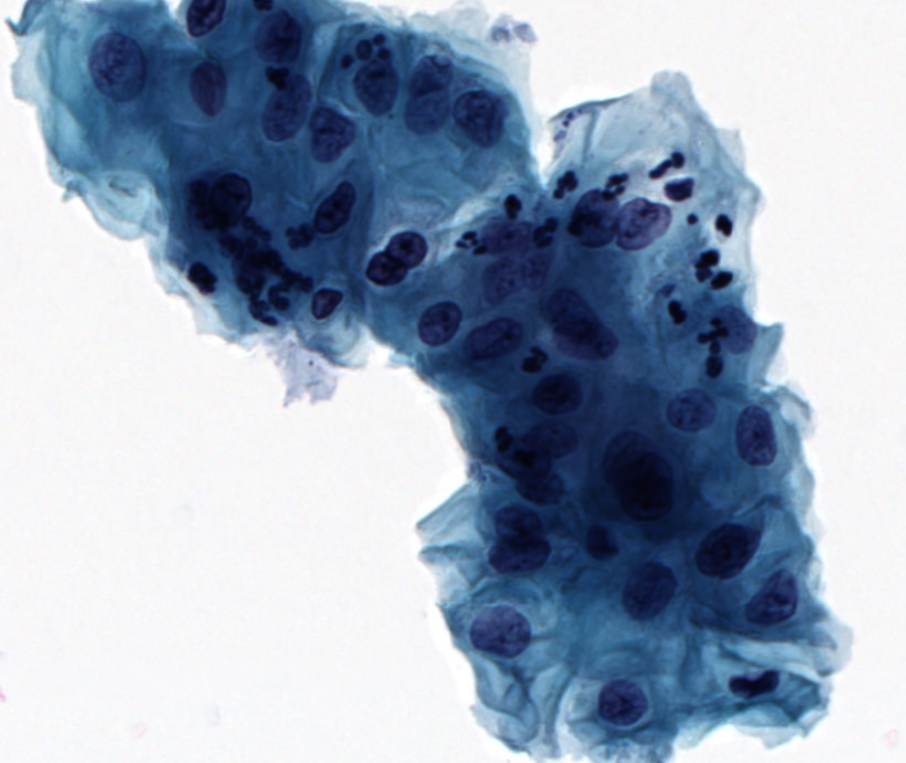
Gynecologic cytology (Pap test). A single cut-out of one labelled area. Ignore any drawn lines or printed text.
Seen here: low-grade squamous intraepithelial lesion (LSIL) (category: epithelial cell abnormality, squamous).